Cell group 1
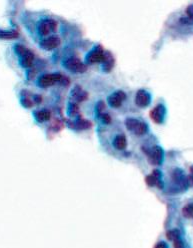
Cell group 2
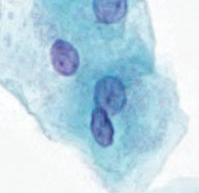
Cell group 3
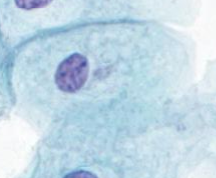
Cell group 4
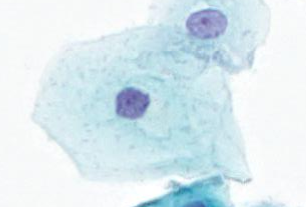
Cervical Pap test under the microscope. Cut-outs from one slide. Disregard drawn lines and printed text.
Cell group 1: neutrophil(s)
Cell group 2: intermediate squamous cell(s)
Cell group 3: intermediate squamous cell(s)
Cell group 4: intermediate squamous cell(s)